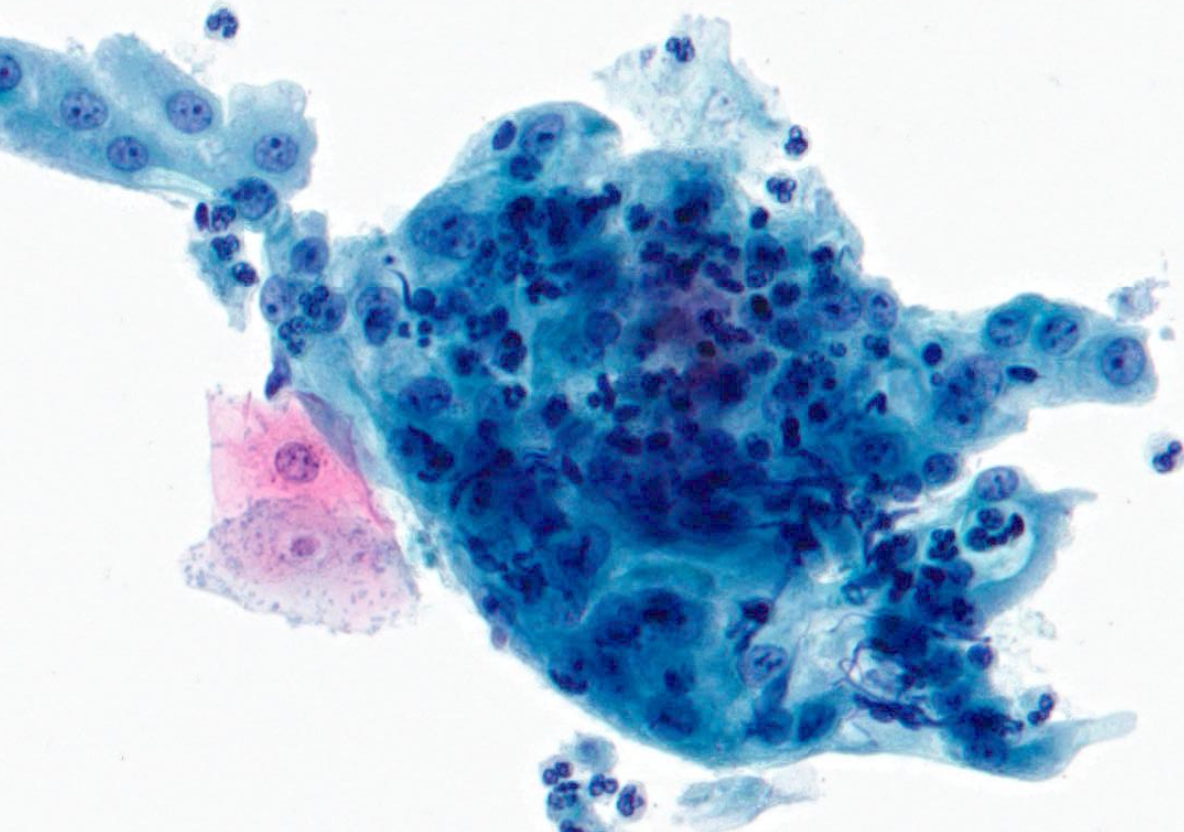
Cervical Pap test under the microscope.
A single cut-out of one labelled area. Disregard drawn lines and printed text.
This shows squamous metaplasia.